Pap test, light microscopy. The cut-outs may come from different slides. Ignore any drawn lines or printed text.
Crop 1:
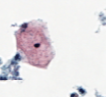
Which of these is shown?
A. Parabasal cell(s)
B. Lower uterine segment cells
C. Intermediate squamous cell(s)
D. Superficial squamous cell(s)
D. Superficial squamous cell(s)
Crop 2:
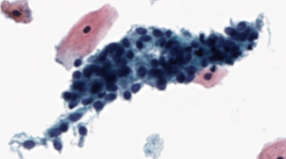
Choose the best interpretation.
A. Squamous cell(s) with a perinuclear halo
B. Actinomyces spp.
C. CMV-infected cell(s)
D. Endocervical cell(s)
D. Endocervical cell(s)